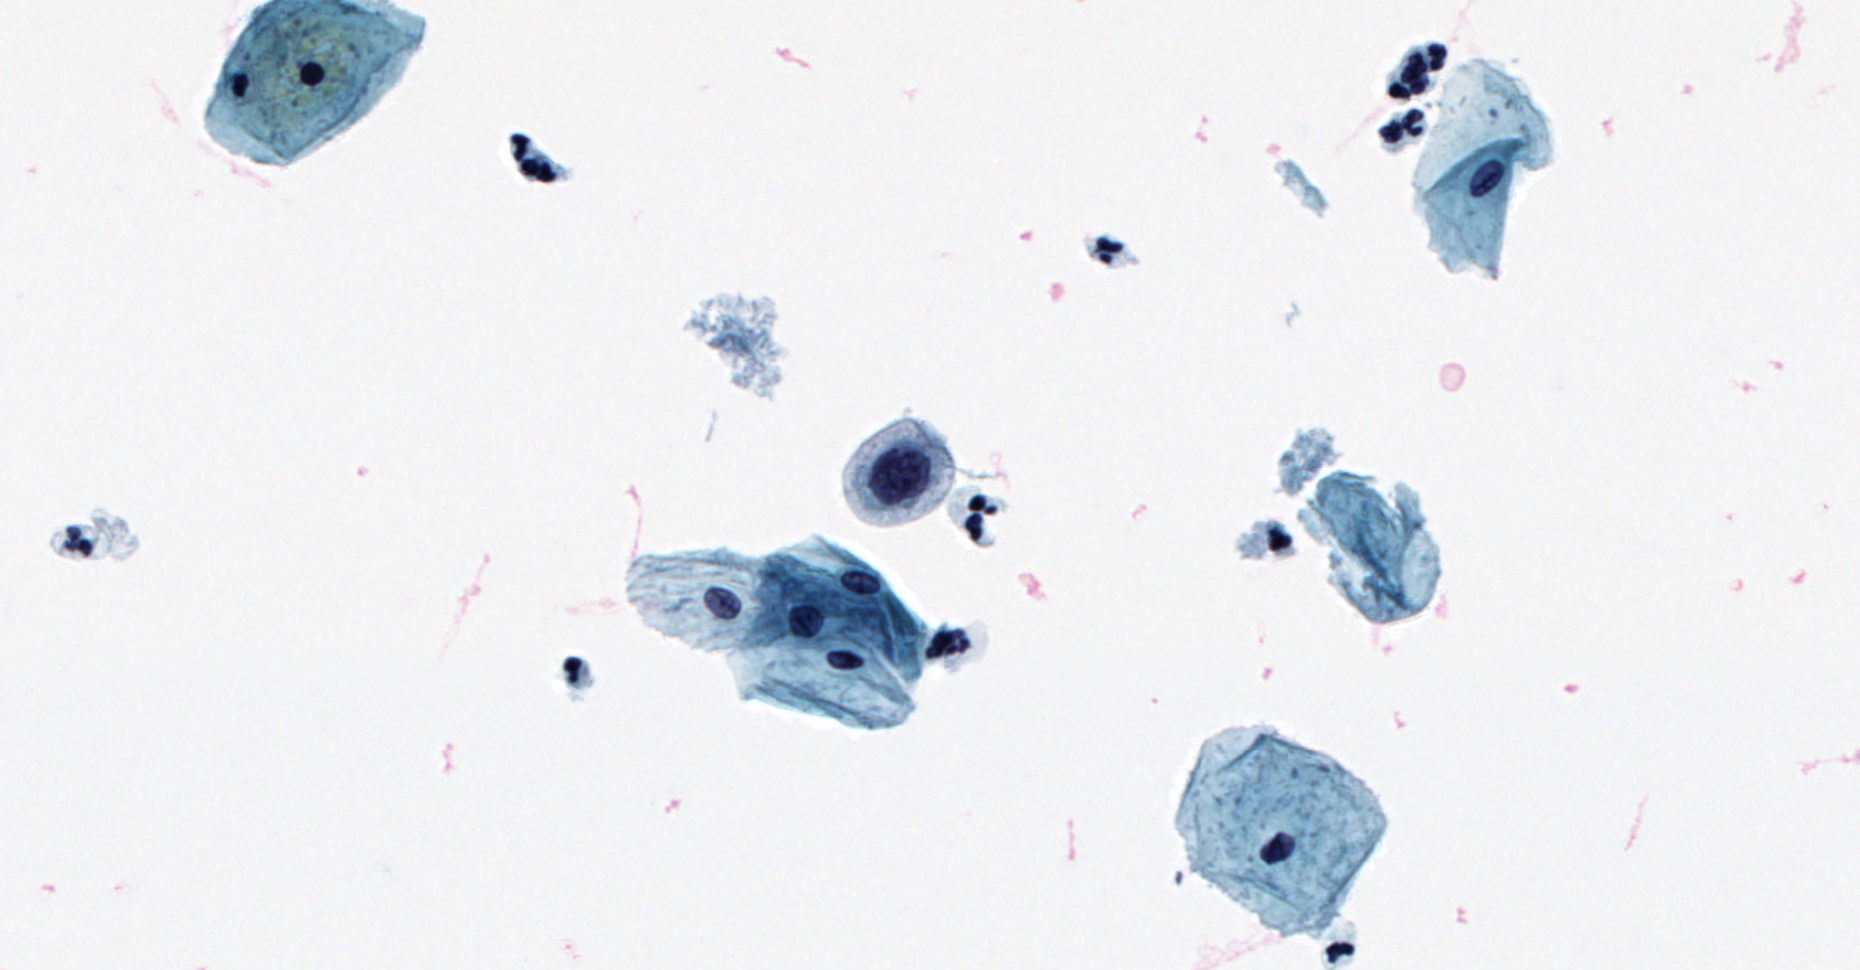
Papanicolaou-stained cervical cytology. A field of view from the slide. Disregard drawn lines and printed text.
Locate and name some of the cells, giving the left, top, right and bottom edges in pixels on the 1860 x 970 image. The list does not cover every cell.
- left=529, top=541, right=986, bottom=781: intermediate squamous cell(s)
- left=756, top=372, right=1027, bottom=541: ASC-H
- left=1145, top=648, right=1486, bottom=965: intermediate squamous cell(s)
- left=1394, top=29, right=1641, bottom=274: intermediate squamous cell(s)